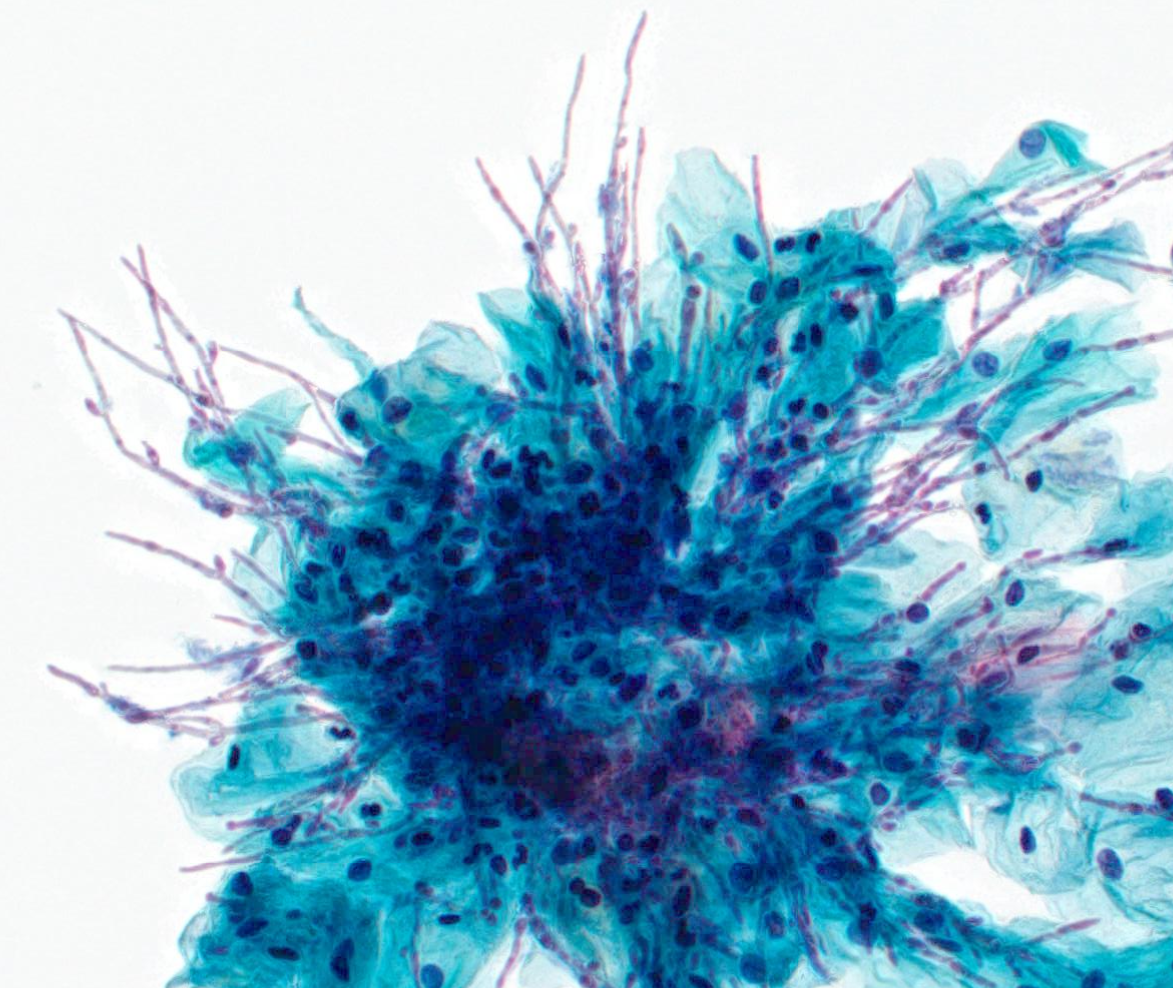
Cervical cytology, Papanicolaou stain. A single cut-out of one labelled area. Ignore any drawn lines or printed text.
Fungal organisms morphologically consistent with Candida spp.